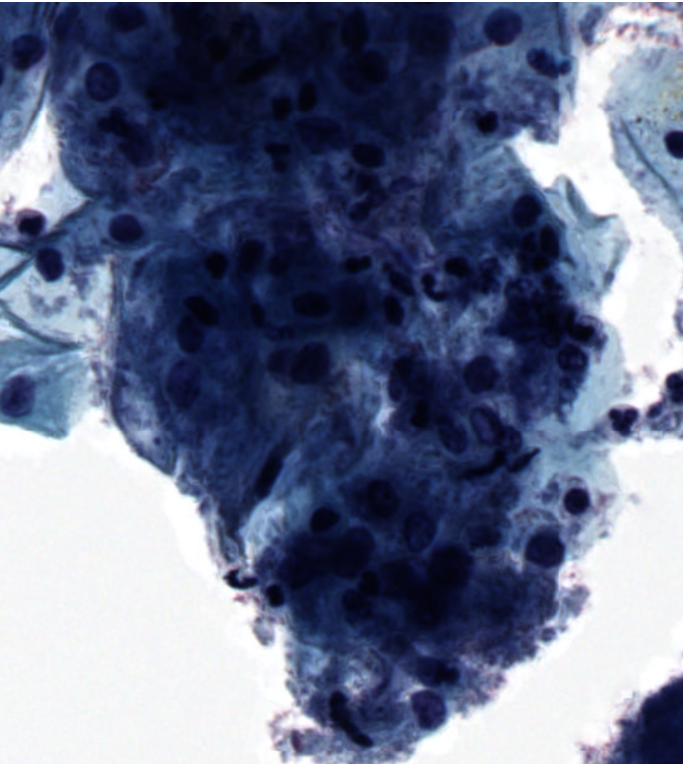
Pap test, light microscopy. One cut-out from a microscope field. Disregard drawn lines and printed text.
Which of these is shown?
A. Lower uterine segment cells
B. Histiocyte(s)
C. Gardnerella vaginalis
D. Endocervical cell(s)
C. Gardnerella vaginalis